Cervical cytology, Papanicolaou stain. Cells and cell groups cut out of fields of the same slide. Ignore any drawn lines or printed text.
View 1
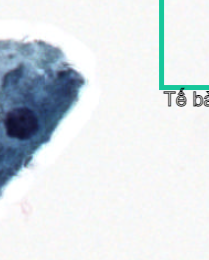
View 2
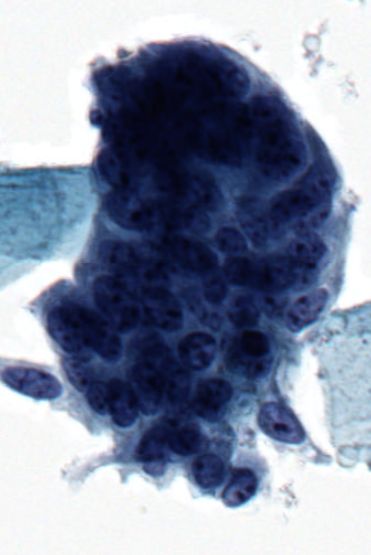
{"view_1": "intermediate squamous cell(s)", "view_2": "atypical glandular cells, favor neoplastic"}